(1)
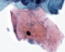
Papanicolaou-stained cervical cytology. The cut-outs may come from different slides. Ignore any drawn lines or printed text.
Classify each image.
Read as superficial squamous cell(s).
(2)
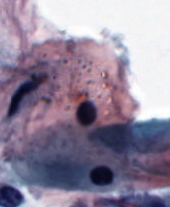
Interpretation: superficial squamous cell(s).
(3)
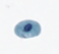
Parabasal cell(s).